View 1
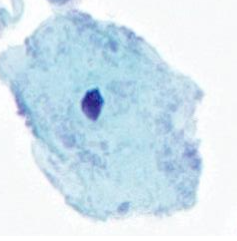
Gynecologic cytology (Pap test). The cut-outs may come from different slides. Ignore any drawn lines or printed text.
{"finding": "intermediate squamous cell(s)", "category": "normal cellular component"}
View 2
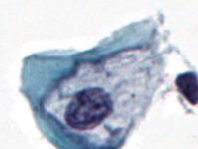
{"finding": "LSIL", "category": "epithelial cell abnormality, squamous"}